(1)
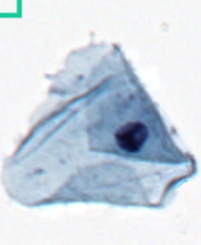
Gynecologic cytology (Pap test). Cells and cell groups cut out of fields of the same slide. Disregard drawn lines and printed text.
Seen here: intermediate squamous cell(s) (category: normal cellular component).
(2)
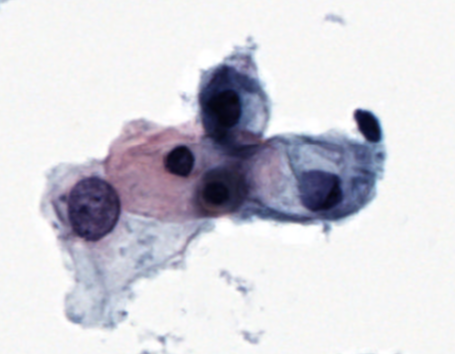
Seen here: low-grade squamous intraepithelial lesion (LSIL) (category: epithelial cell abnormality, squamous).
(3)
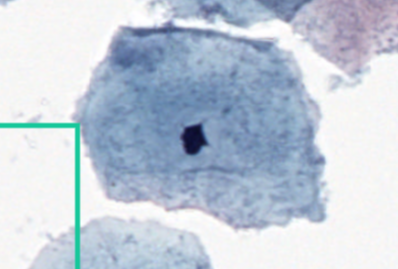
Superficial squamous cell(s).
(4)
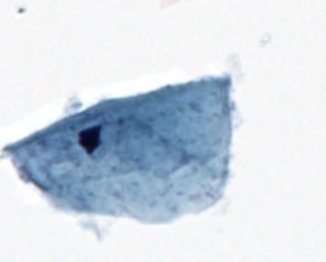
Seen here: superficial squamous cell(s) (category: normal cellular component).
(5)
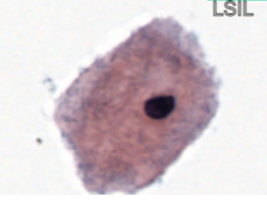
Superficial squamous cell(s).